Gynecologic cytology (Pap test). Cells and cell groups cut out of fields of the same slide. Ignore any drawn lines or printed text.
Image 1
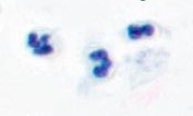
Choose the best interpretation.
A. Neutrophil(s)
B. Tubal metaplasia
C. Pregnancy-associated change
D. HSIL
A. Neutrophil(s)
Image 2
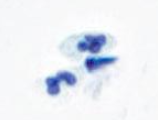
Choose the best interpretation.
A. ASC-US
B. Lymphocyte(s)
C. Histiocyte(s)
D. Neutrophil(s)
D. Neutrophil(s)